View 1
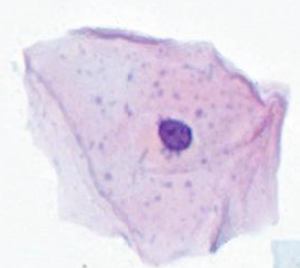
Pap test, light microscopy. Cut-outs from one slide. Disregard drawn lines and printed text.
This shows intermediate squamous cell(s).
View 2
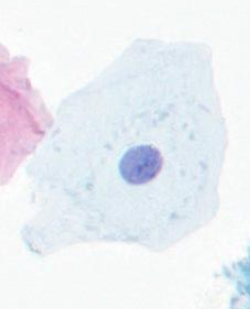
This shows intermediate squamous cell(s).
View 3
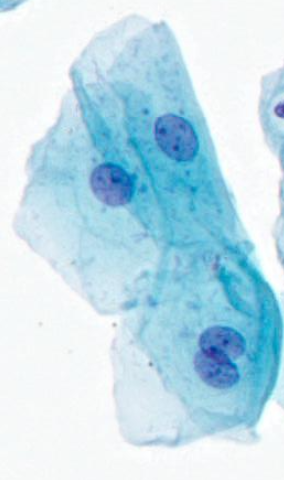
Seen here: intermediate squamous cell(s) (category: normal cellular component).
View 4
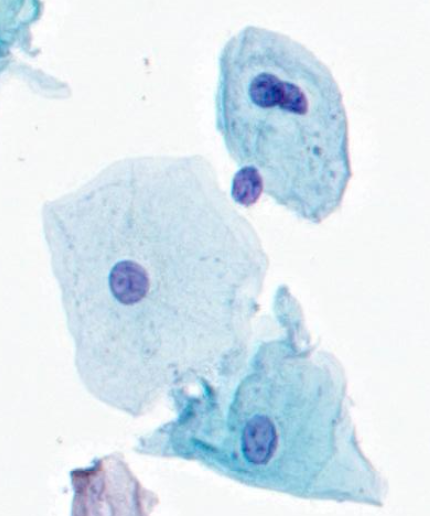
Interpretation: intermediate squamous cell(s).